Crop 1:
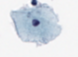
Papanicolaou-stained cervical cytology.
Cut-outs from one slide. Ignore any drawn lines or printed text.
This shows superficial squamous cell(s).
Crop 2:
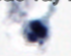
This shows neutrophil(s).
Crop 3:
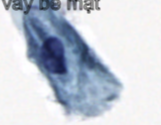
Interpretation: intermediate squamous cell(s).
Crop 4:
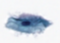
Read as intermediate squamous cell(s).
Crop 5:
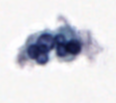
The finding here is neutrophil(s).
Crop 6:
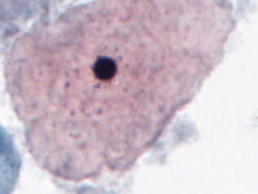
The finding here is superficial squamous cell(s).
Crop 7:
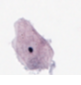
Seen here: superficial squamous cell(s) (category: normal cellular component).
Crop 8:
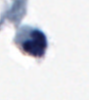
The finding here is neutrophil(s).